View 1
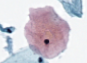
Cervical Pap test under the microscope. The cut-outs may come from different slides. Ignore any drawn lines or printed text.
Finding: superficial squamous cell(s)
Category: normal cellular component
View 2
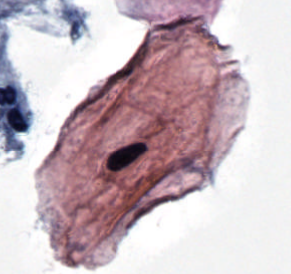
Finding: superficial squamous cell(s)
Category: normal cellular component
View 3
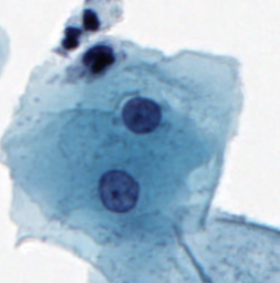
Finding: intermediate squamous cell(s)
Category: normal cellular component
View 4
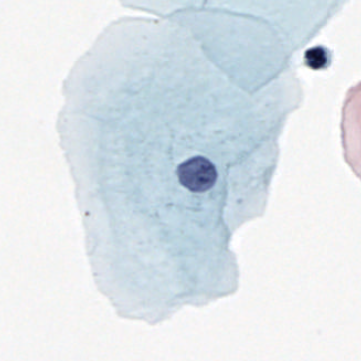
Finding: intermediate squamous cell(s)
Category: normal cellular component
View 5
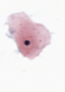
Finding: superficial squamous cell(s)
Category: normal cellular component
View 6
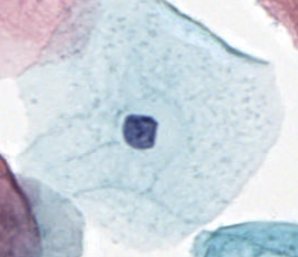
Finding: intermediate squamous cell(s)
Category: normal cellular component
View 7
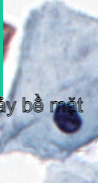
Finding: intermediate squamous cell(s)
Category: normal cellular component
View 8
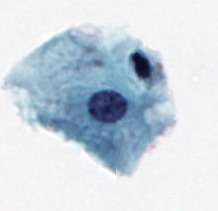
Finding: intermediate squamous cell(s)
Category: normal cellular component